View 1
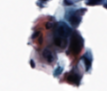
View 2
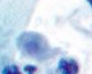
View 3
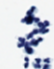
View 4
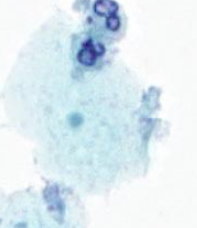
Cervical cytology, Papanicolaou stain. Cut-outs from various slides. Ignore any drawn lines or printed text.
View 1: keratotic change
View 2: Trichomonas vaginalis
View 3: neutrophil(s)
View 4: superficial squamous cell(s)